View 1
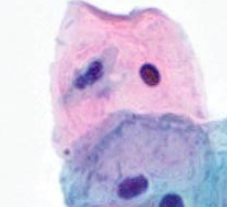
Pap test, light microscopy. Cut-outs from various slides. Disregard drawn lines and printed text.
Finding: superficial squamous cell(s)
Category: normal cellular component
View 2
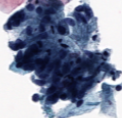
Finding: endocervical glandular cell(s)
Category: normal cellular component
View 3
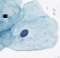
Finding: squamous cell(s) with repair
Category: non-neoplastic finding